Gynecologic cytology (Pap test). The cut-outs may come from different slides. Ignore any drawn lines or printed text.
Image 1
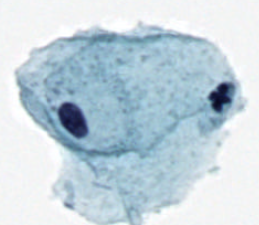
Read as intermediate squamous cell(s).
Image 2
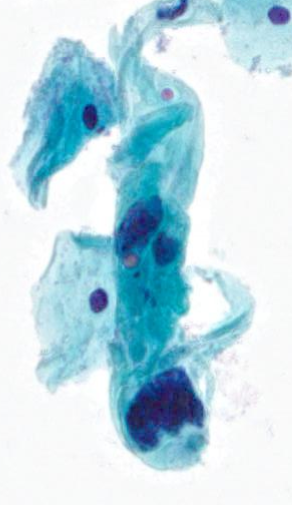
Atypical squamous cells, cannot exclude HSIL (ASC-H).
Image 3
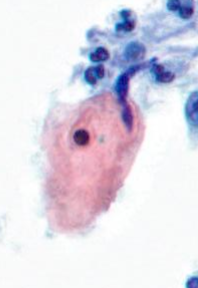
The finding here is superficial squamous cell(s).
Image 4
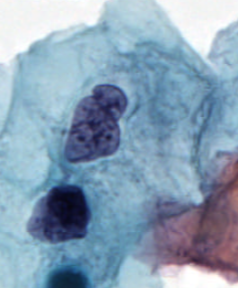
Interpretation: LSIL.
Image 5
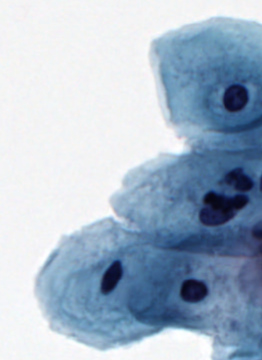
Seen here: intermediate squamous cell(s) (category: normal cellular component).
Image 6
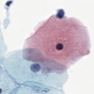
Interpretation: superficial squamous cell(s).
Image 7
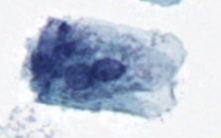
Superficial squamous cell(s).
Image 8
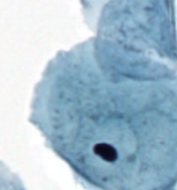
Superficial squamous cell(s). Category: normal cellular component.